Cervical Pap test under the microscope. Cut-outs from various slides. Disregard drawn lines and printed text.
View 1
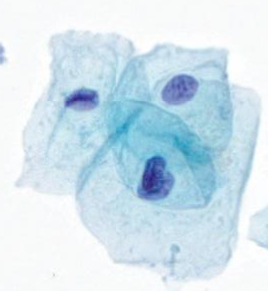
{"finding": "intermediate squamous cell(s)", "category": "normal cellular component"}
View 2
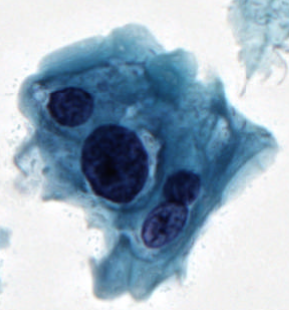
{"finding": "LSIL", "category": "epithelial cell abnormality, squamous"}
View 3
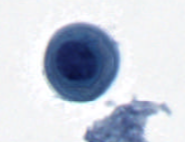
{"finding": "parabasal cell(s)", "category": "normal cellular component"}